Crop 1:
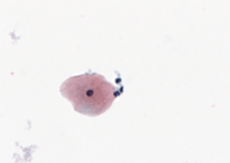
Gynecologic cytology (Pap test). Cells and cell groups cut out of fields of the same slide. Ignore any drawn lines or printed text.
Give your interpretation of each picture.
This shows superficial squamous cell(s).
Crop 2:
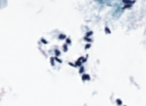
This shows polymorphonuclear neutrophil(s).
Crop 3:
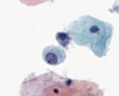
ASC-US.
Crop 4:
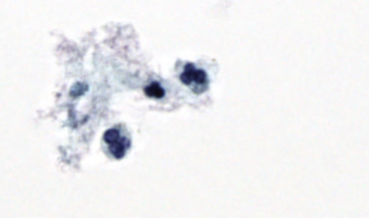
Polymorphonuclear neutrophil(s).
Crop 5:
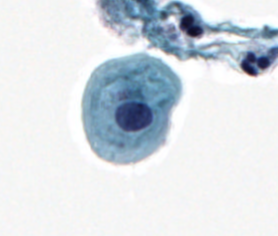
Read as ASC-US.